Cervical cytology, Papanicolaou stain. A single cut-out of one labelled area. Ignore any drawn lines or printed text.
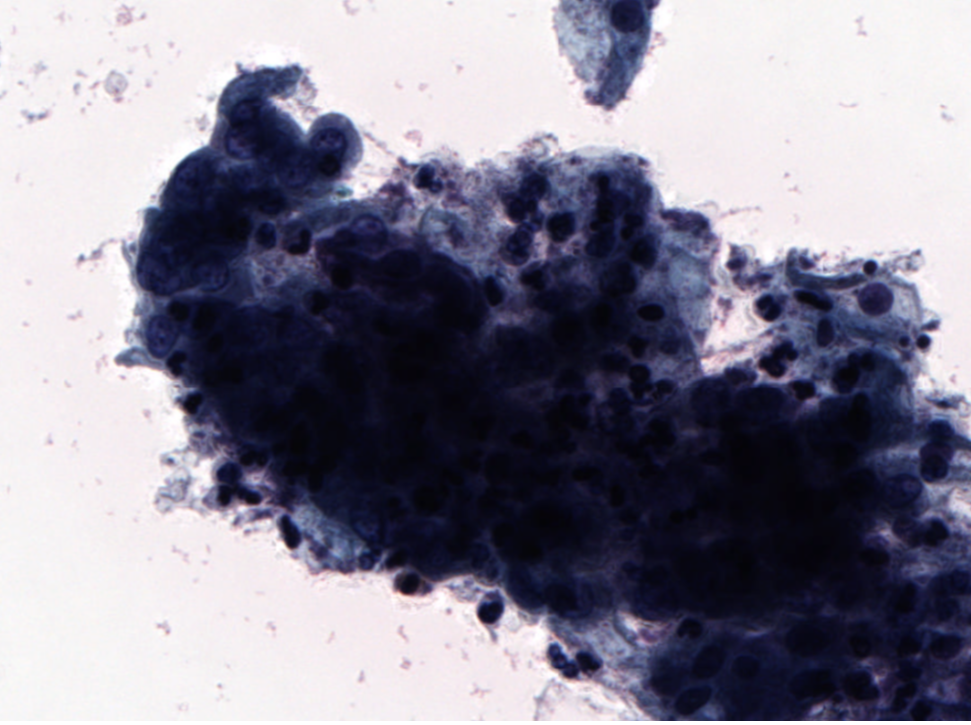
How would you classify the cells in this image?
Endocervical glandular cell(s).